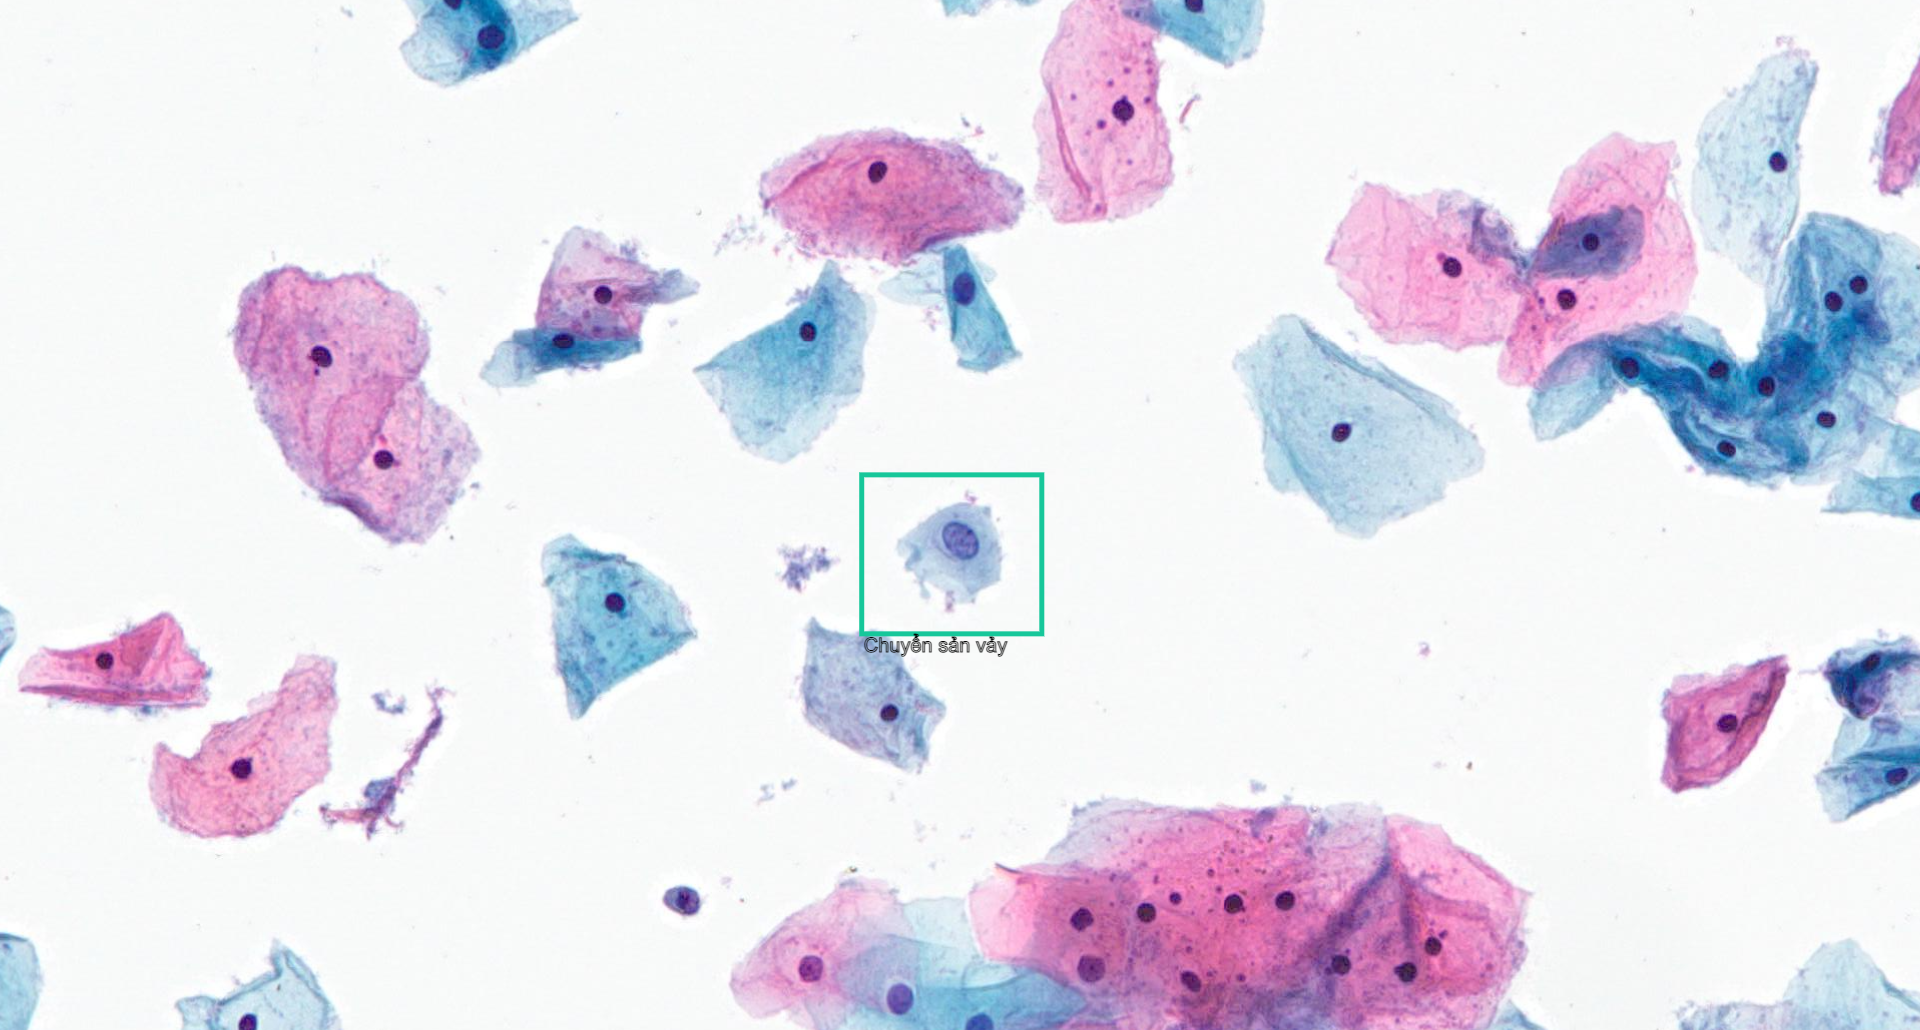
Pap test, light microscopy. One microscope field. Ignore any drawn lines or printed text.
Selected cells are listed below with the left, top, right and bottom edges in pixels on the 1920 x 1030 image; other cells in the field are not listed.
1. Superficial squamous cell(s): left=132, top=639, right=360, bottom=877
2. Superficial squamous cell(s): left=531, top=530, right=725, bottom=734
3. Superficial squamous cell(s): left=727, top=85, right=1042, bottom=270
4. Squamous metaplasia: left=862, top=475, right=1042, bottom=634
5. Superficial squamous cell(s): left=1021, top=0, right=1193, bottom=264
6. Superficial squamous cell(s): left=1180, top=282, right=1512, bottom=554